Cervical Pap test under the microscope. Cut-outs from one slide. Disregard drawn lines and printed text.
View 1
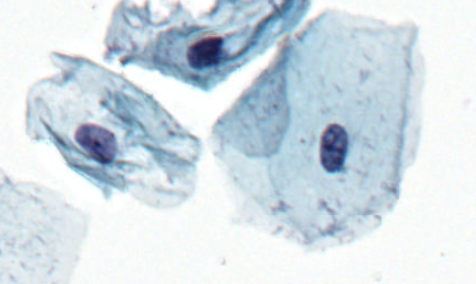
The finding here is intermediate squamous cell(s).
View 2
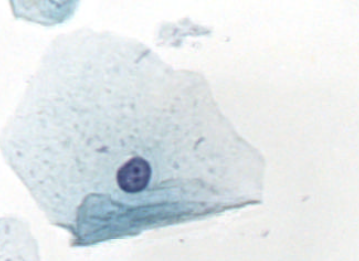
Read as intermediate squamous cell(s).
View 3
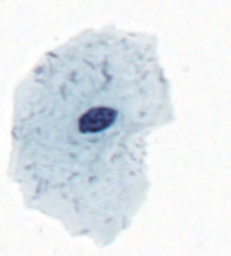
This shows intermediate squamous cell(s).
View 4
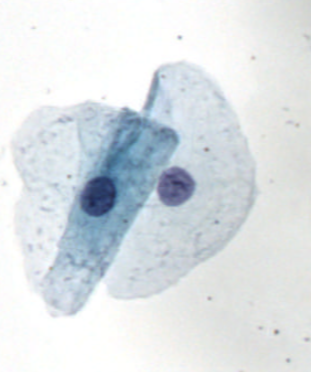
Intermediate squamous cell(s).
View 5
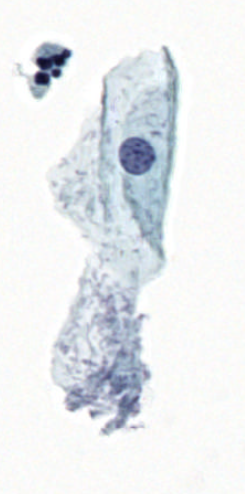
Interpretation: intermediate squamous cell(s).
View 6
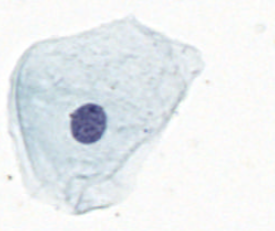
The finding here is intermediate squamous cell(s).